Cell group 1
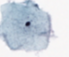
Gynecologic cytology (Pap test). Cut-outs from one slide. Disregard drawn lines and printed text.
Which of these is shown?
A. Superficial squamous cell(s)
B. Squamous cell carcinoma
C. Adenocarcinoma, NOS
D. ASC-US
A. Superficial squamous cell(s)
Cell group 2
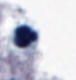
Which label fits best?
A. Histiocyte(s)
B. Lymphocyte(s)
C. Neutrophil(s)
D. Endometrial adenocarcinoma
C. Neutrophil(s)
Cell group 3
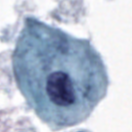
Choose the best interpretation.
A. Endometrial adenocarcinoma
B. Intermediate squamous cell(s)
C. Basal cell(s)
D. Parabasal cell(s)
B. Intermediate squamous cell(s)